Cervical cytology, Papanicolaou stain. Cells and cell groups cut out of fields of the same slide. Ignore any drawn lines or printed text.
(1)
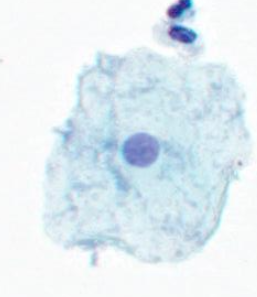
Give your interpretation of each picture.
This shows intermediate squamous cell(s).
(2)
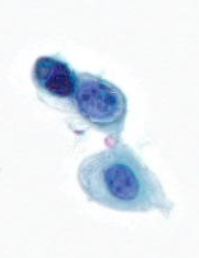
Interpretation: high-grade squamous intraepithelial lesion (HSIL).
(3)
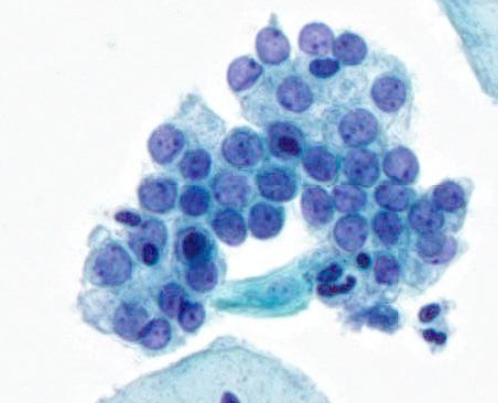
Endocervical glandular cell(s). Category: normal cellular component.
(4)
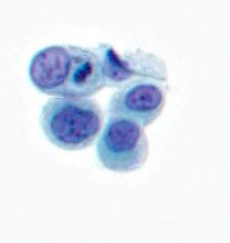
High-grade squamous intraepithelial lesion (HSIL). Category: epithelial cell abnormality, squamous.
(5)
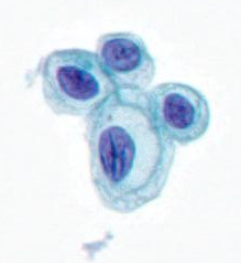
Atypical squamous cells, cannot exclude HSIL (ASC-H). Category: epithelial cell abnormality, squamous.
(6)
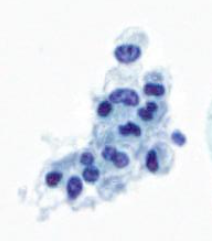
This shows polymorphonuclear neutrophil(s).
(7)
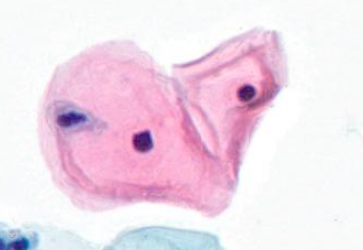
Superficial squamous cell(s). Category: normal cellular component.
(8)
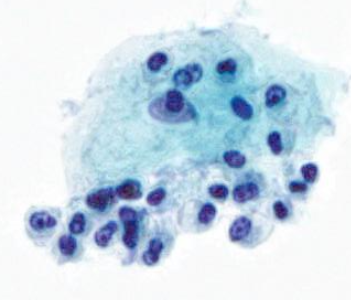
Read as polymorphonuclear neutrophil(s).